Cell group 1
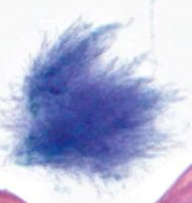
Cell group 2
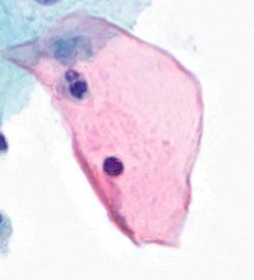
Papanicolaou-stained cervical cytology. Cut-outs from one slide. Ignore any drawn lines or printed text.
Cell group 1: bacteria morphologically consistent with Actinomyces spp.
Cell group 2: superficial squamous cell(s)